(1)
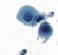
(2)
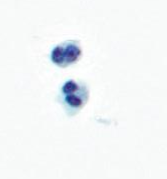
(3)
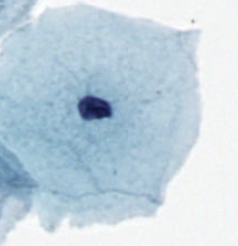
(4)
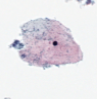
Cervical cytology, Papanicolaou stain.
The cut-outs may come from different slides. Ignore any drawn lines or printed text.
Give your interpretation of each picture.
Image 1: squamous metaplasia
Image 2: polymorphonuclear neutrophil(s)
Image 3: intermediate squamous cell(s)
Image 4: superficial squamous cell(s)